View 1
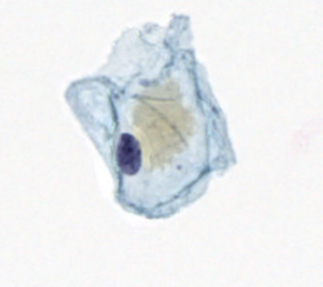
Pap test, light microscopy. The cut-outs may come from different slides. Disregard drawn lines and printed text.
Intermediate squamous cell(s). Category: normal cellular component.
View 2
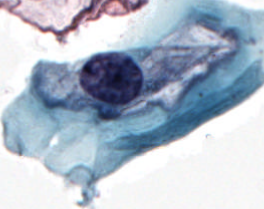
The finding here is low-grade squamous intraepithelial lesion (LSIL).
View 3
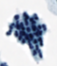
Read as squamous metaplasia.